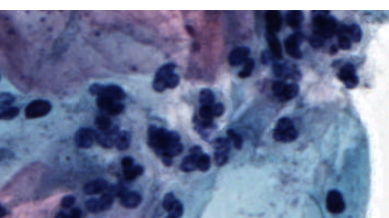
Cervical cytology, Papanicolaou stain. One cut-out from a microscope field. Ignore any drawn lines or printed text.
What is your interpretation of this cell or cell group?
Interpretation: neutrophil(s).